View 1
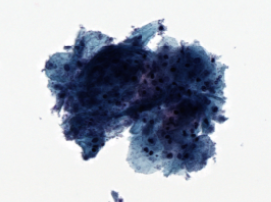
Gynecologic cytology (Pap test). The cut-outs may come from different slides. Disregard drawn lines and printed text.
Finding: shift in flora suggestive of bacterial vaginosis
Category: organism
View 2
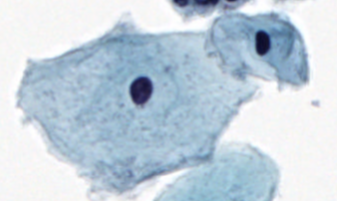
Finding: intermediate squamous cell(s)
Category: normal cellular component
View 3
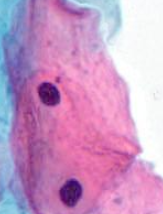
Finding: superficial squamous cell(s)
Category: normal cellular component
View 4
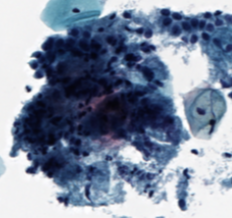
Finding: endocervical cell(s)
Category: normal cellular component
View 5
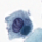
Finding: atypical squamous cells, cannot exclude HSIL (ASC-H)
Category: epithelial cell abnormality, squamous
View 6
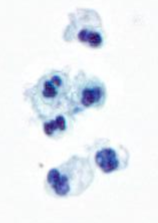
Finding: polymorphonuclear neutrophil(s)